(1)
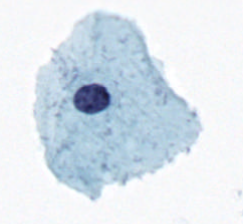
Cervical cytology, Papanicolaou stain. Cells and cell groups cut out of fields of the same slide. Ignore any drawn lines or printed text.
Intermediate squamous cell(s). Category: normal cellular component.
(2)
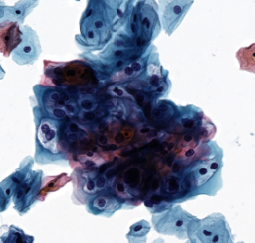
The finding here is low-grade squamous intraepithelial lesion (LSIL).
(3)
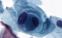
Seen here: low-grade squamous intraepithelial lesion (LSIL) (category: epithelial cell abnormality, squamous).
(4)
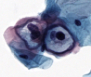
Interpretation: low-grade squamous intraepithelial lesion (LSIL).